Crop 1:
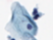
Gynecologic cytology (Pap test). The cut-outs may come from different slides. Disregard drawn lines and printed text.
Finding: squamous cell(s) with a perinuclear halo
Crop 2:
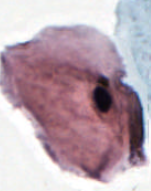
Finding: superficial squamous cell(s)
Category: normal cellular component
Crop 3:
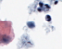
Finding: Trichomonas vaginalis
Category: organism
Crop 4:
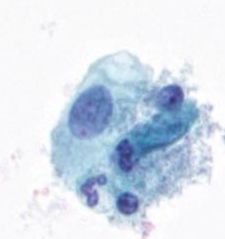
Finding: ASC-US
Category: epithelial cell abnormality, squamous